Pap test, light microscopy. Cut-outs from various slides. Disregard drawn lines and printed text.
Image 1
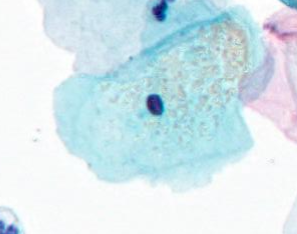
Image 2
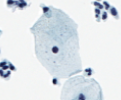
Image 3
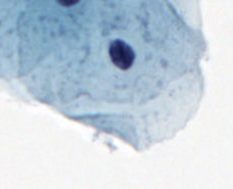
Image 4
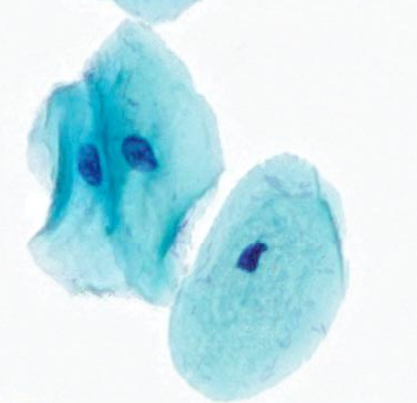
Image 1: superficial squamous cell(s)
Image 2: superficial squamous cell(s)
Image 3: intermediate squamous cell(s)
Image 4: intermediate squamous cell(s)